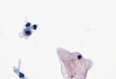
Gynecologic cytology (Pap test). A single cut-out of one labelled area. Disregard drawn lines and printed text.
Read as neutrophil(s).